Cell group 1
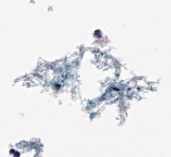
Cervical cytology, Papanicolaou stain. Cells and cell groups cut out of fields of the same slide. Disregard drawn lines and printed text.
Candida spp.
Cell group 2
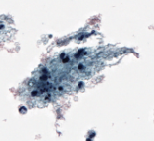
Read as Candida spp.
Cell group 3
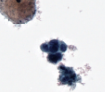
Interpretation: atypical glandular cells, not otherwise specified (AGC-NOS).
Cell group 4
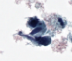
Interpretation: atypical glandular cells, not otherwise specified (AGC-NOS).
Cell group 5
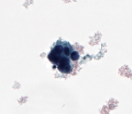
The finding here is atypical glandular cells, not otherwise specified (AGC-NOS).
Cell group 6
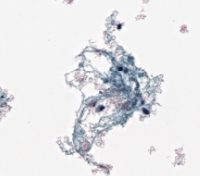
Interpretation: Candida spp.